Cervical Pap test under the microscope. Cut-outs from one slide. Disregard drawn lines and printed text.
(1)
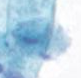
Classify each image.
Trichomonas vaginalis. Category: organism.
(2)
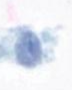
Read as Trichomonas vaginalis.
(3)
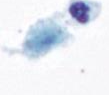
Trichomonas vaginalis.
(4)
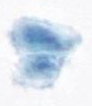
This shows Trichomonas vaginalis.
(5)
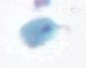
Seen here: Trichomonas vaginalis (category: organism).
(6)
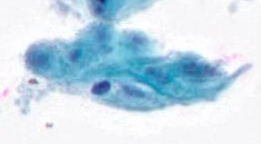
Trichomonas vaginalis. Category: organism.